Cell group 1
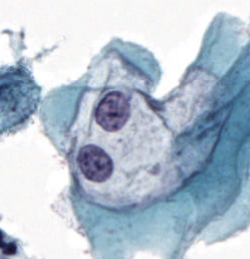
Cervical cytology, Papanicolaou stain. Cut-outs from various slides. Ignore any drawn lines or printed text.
Read as low-grade squamous intraepithelial lesion (LSIL).
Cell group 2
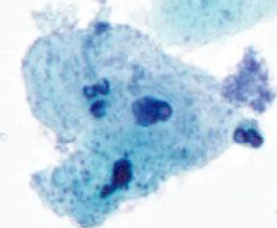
The finding here is Gardnerella vaginalis (shift in flora suggestive of bacterial vaginosis).
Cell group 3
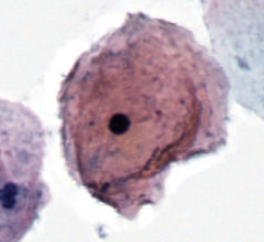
Interpretation: superficial squamous cell(s).
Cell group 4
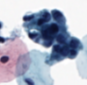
Endocervical cell(s). Category: normal cellular component.
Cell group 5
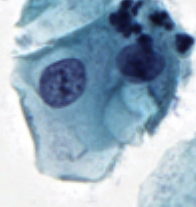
Interpretation: intermediate squamous cell(s).
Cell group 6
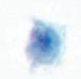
Read as Trichomonas vaginalis.